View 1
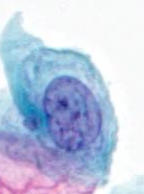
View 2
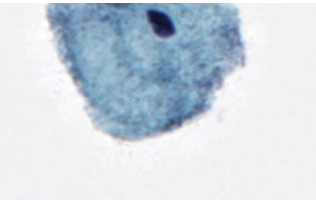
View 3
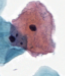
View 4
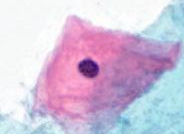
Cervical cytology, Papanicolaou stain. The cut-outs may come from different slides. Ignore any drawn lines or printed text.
View 1: ASC-H
View 2: superficial squamous cell(s)
View 3: superficial squamous cell(s)
View 4: superficial squamous cell(s)